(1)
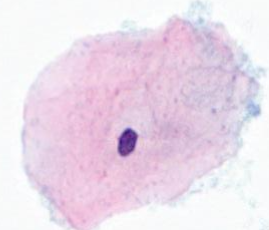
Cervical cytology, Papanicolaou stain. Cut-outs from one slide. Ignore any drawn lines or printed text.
Finding: superficial squamous cell(s)
Category: normal cellular component
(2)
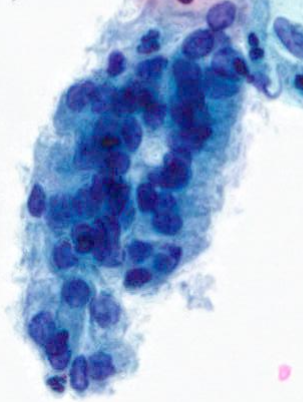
Finding: endocervical glandular cell(s)
Category: normal cellular component
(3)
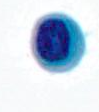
Finding: HSIL
Category: epithelial cell abnormality, squamous
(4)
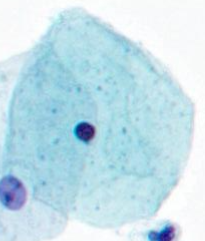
Finding: superficial squamous cell(s)
Category: normal cellular component
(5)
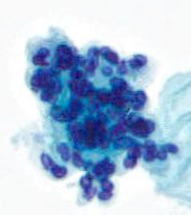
Finding: neutrophil(s)